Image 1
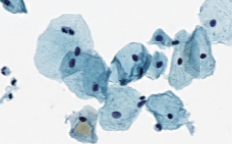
Cervical cytology, Papanicolaou stain.
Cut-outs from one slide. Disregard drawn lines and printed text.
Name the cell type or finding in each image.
This shows intermediate squamous cell(s).
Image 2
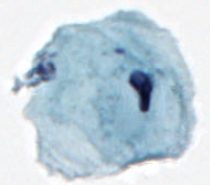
Intermediate squamous cell(s). Category: normal cellular component.
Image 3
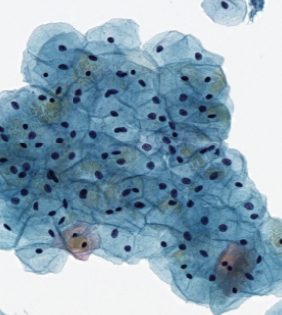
Seen here: intermediate squamous cell(s) (category: normal cellular component).
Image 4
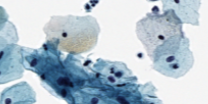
Interpretation: intermediate squamous cell(s).
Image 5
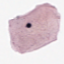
Read as superficial squamous cell(s).